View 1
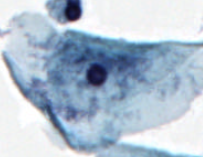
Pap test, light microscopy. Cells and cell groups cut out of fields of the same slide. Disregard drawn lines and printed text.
Read as superficial squamous cell(s).
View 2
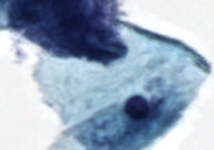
Seen here: superficial squamous cell(s) (category: normal cellular component).